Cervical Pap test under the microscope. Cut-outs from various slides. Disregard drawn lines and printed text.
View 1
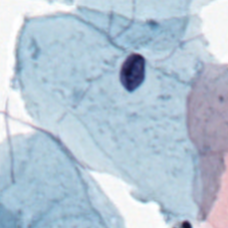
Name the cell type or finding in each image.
Seen here: intermediate squamous cell(s) (category: normal cellular component).
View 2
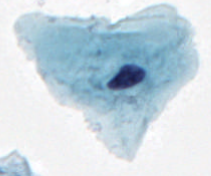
Interpretation: intermediate squamous cell(s).
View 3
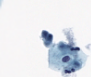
Read as Trichomonas vaginalis.
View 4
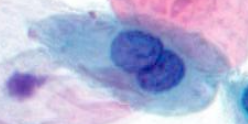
Atypical squamous cells of undetermined significance (ASC-US).